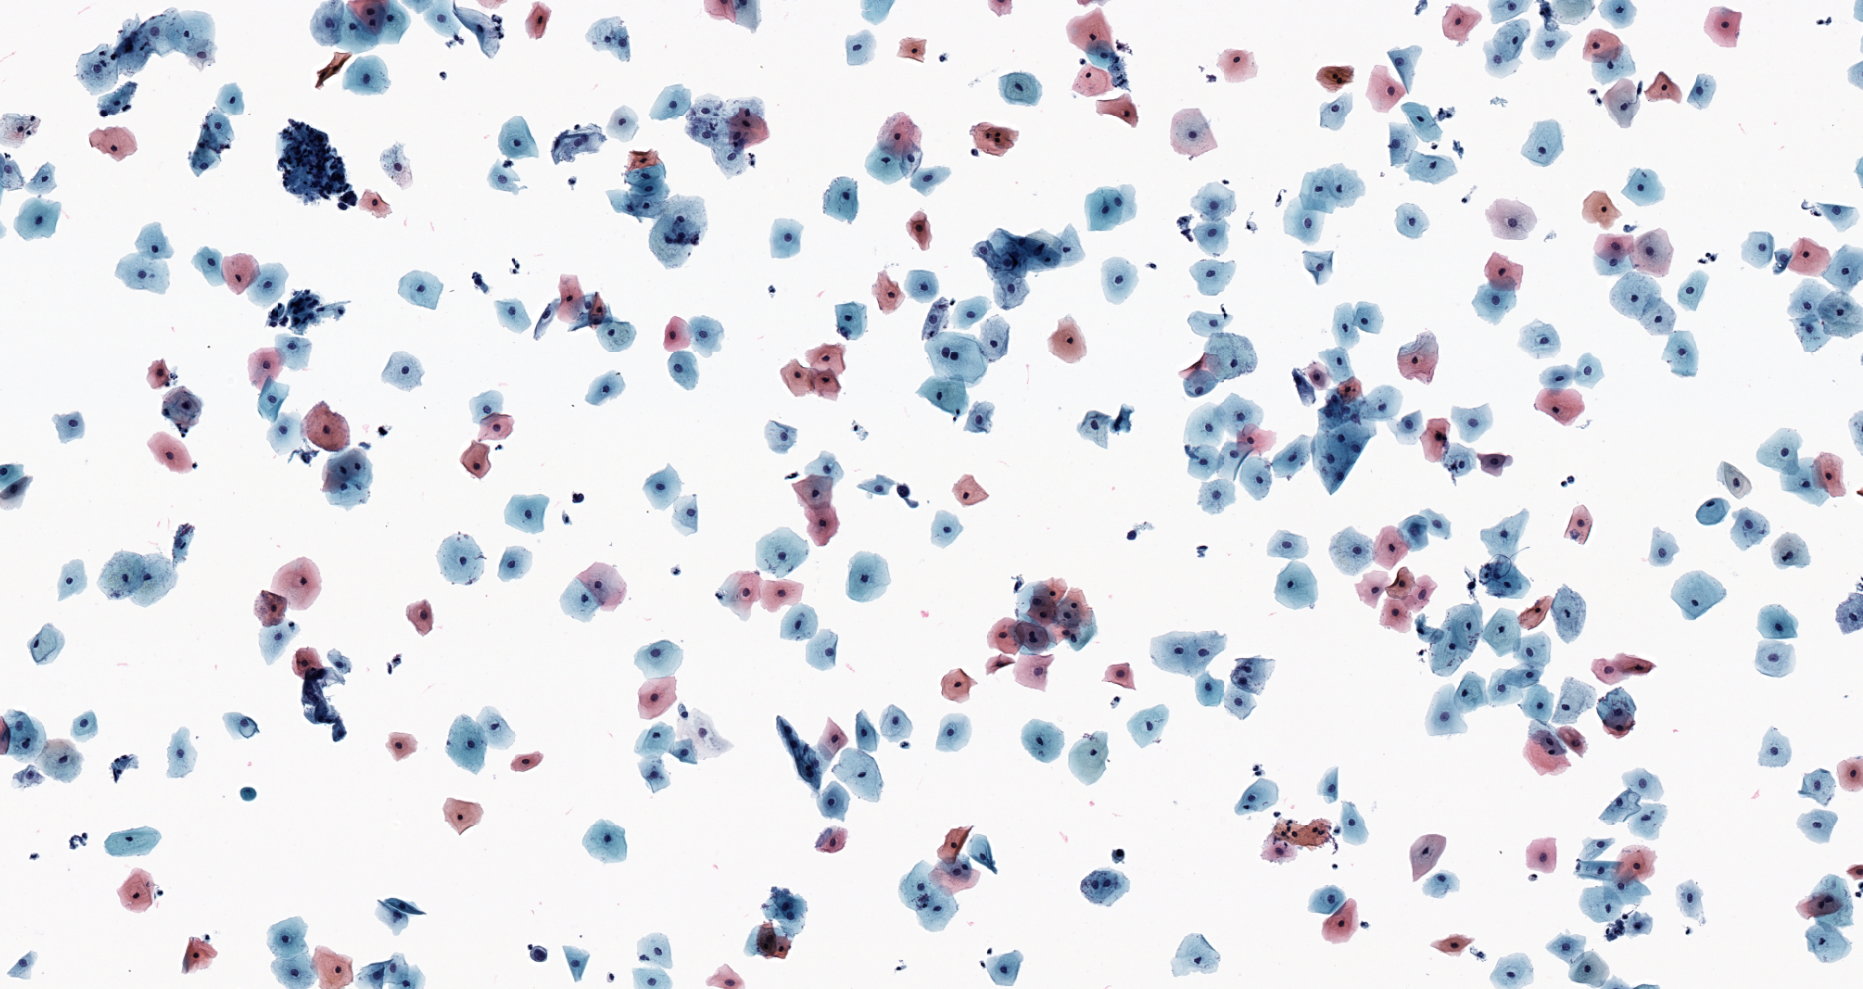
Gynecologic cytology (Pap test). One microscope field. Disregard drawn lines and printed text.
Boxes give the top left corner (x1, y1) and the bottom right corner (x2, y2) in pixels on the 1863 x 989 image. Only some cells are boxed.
- x1=248, y1=285, x2=339, y2=335: endocervical glandular cell(s)
- x1=453, y1=261, x2=497, y2=298: endocervical glandular cell(s)